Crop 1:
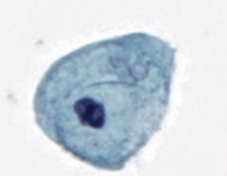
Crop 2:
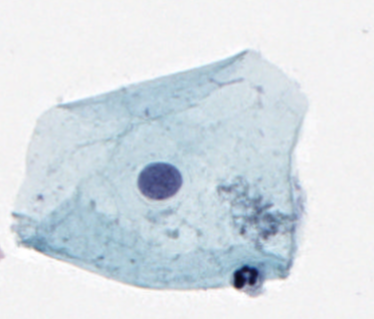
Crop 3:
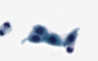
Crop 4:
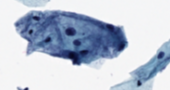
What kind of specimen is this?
Papanicolaou-stained cervical cytology.
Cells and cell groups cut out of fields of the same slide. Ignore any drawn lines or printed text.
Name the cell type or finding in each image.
Crop 1: squamous metaplasia
Crop 2: intermediate squamous cell(s)
Crop 3: squamous metaplasia
Crop 4: Gardnerella vaginalis (shift in flora suggestive of bacterial vaginosis)